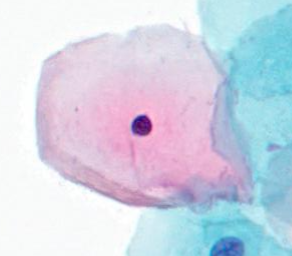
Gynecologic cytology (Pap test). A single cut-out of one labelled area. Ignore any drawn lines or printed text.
Superficial squamous cell(s). Category: normal cellular component.